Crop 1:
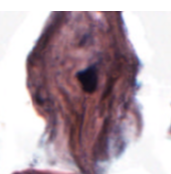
Cervical Pap test under the microscope.
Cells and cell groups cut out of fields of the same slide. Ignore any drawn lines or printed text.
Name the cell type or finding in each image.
Superficial squamous cell(s). Category: normal cellular component.
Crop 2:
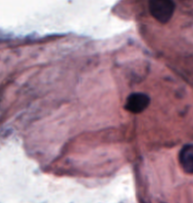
Superficial squamous cell(s).
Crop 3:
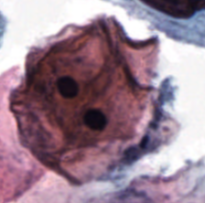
Superficial squamous cell(s).
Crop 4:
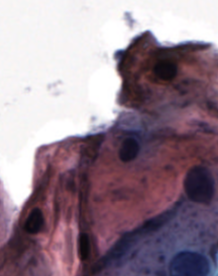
Seen here: superficial squamous cell(s) (category: normal cellular component).
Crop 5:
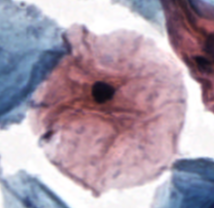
This shows superficial squamous cell(s).
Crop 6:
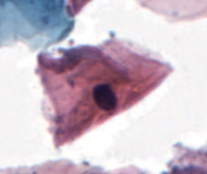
Read as superficial squamous cell(s).